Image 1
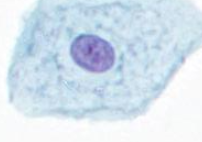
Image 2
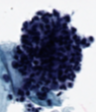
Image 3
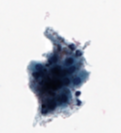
Gynecologic cytology (Pap test).
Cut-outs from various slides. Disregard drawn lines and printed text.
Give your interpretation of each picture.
Image 1: Gardnerella vaginalis (shift in flora suggestive of bacterial vaginosis)
Image 2: endocervical cell(s)
Image 3: parabasal cell(s)